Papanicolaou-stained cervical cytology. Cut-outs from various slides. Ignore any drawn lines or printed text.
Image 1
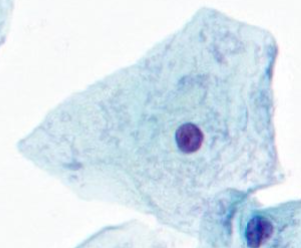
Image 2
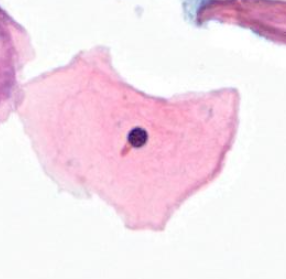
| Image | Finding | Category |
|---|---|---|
| 1 | ASC-US | epithelial cell abnormality, squamous |
| 2 | superficial squamous cell(s) | normal cellular component |